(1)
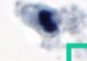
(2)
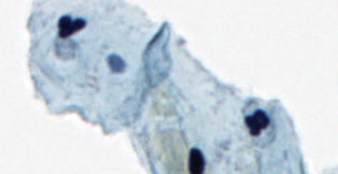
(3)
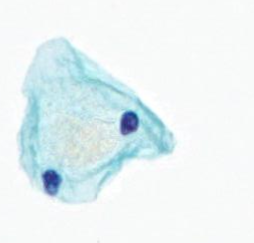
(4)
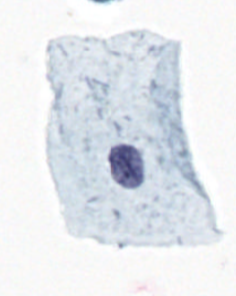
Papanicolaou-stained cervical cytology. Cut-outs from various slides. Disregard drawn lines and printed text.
Image 1: polymorphonuclear neutrophil(s)
Image 2: superficial squamous cell(s)
Image 3: intermediate squamous cell(s)
Image 4: intermediate squamous cell(s)